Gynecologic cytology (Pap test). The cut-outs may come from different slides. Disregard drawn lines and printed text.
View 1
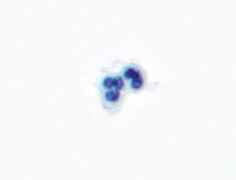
Neutrophil(s).
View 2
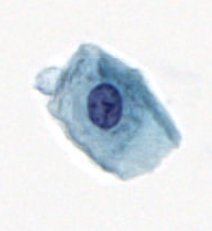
Seen here: intermediate squamous cell(s) (category: normal cellular component).
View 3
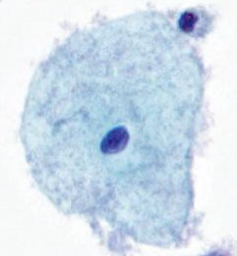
The finding here is shift in flora suggestive of bacterial vaginosis.
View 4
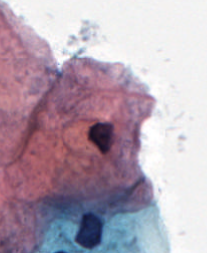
The finding here is superficial squamous cell(s).
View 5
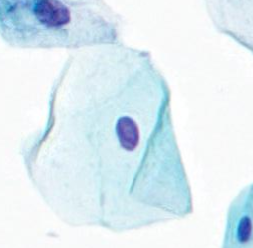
Interpretation: atypical squamous cells of undetermined significance (ASC-US).
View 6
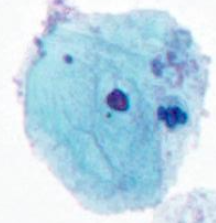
Superficial squamous cell(s). Category: normal cellular component.